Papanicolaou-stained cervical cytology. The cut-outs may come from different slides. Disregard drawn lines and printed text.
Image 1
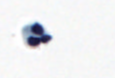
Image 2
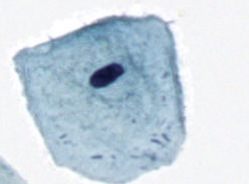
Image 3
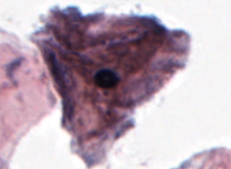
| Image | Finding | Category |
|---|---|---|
| 1 | neutrophil(s) | - |
| 2 | superficial squamous cell(s) | normal cellular component |
| 3 | superficial squamous cell(s) | normal cellular component |